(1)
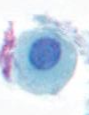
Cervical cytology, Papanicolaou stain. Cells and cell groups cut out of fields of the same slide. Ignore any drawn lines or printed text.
This shows basal cell(s).
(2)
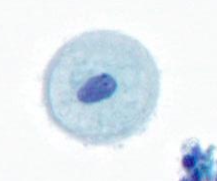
This shows intermediate squamous cell(s).
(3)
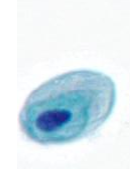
Squamous metaplasia. Category: non-neoplastic finding.
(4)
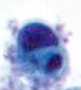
Seen here: high-grade squamous intraepithelial lesion (HSIL) (category: epithelial cell abnormality, squamous).
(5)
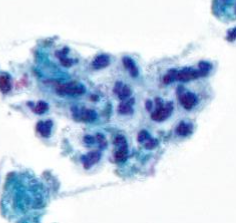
Read as polymorphonuclear neutrophil(s).
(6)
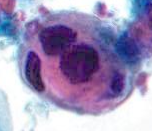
High-grade squamous intraepithelial lesion (HSIL).